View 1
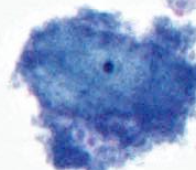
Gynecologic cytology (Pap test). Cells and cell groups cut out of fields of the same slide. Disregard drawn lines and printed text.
Finding: Gardnerella vaginalis (shift in flora suggestive of bacterial vaginosis)
Category: organism
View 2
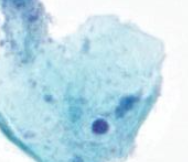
Finding: superficial squamous cell(s)
Category: normal cellular component
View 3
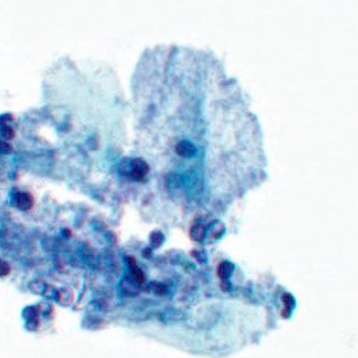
Finding: Gardnerella vaginalis (shift in flora suggestive of bacterial vaginosis)
Category: organism
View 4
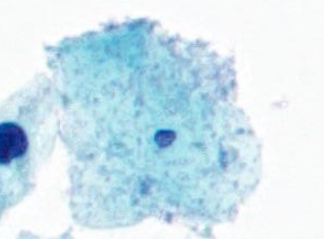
Finding: Gardnerella vaginalis (shift in flora suggestive of bacterial vaginosis)
Category: organism